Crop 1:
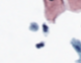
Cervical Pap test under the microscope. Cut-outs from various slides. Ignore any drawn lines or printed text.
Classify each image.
Read as Trichomonas vaginalis.
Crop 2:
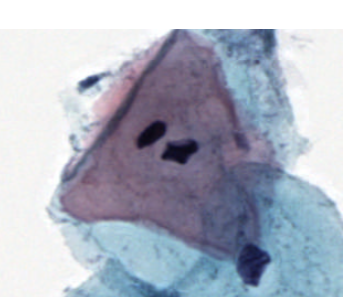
This shows superficial squamous cell(s).
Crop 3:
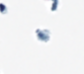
The finding here is Trichomonas vaginalis.
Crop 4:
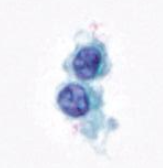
The finding here is HSIL.
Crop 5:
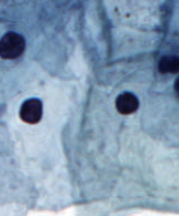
The finding here is superficial squamous cell(s).